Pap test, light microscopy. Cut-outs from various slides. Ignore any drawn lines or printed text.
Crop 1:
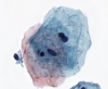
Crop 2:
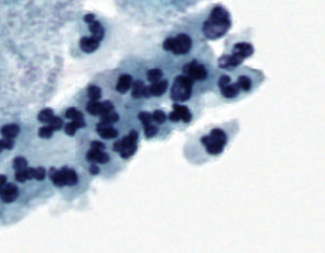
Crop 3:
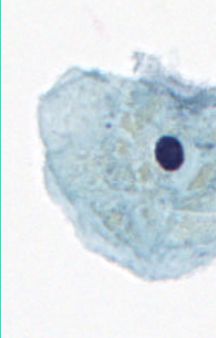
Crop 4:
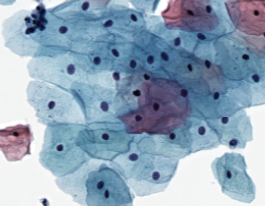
{"crop_1": "superficial squamous cell(s)", "crop_2": "neutrophil(s)", "crop_3": "intermediate squamous cell(s)", "crop_4": "intermediate squamous cell(s)"}